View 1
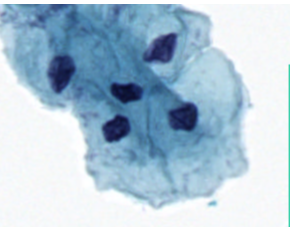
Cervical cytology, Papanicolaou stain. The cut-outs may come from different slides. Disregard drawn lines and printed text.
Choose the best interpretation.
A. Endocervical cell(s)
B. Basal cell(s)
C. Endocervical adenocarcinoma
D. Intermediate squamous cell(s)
D. Intermediate squamous cell(s)
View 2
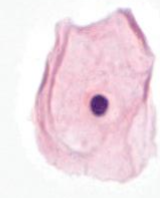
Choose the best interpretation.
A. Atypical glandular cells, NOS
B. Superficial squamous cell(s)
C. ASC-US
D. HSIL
B. Superficial squamous cell(s)
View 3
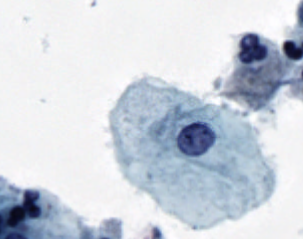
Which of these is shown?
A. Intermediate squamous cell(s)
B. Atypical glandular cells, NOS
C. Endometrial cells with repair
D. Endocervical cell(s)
A. Intermediate squamous cell(s)